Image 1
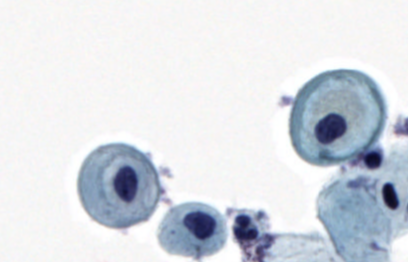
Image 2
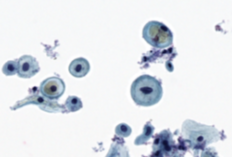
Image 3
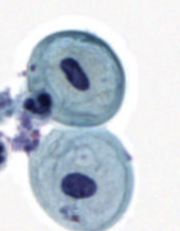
Gynecologic cytology (Pap test).
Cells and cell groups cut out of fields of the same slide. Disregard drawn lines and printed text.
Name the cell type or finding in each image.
Image 1: parabasal cell(s)
Image 2: parabasal cell(s)
Image 3: parabasal cell(s)